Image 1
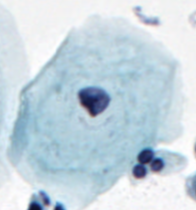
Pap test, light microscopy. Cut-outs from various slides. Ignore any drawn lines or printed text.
Finding: superficial squamous cell(s)
Category: normal cellular component
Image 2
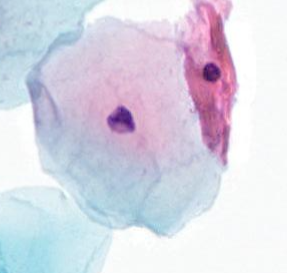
Finding: intermediate squamous cell(s)
Category: normal cellular component
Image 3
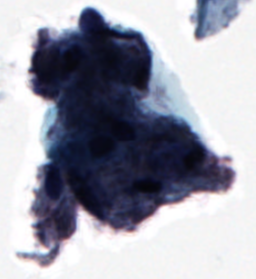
Finding: endocervical cell(s)
Category: normal cellular component
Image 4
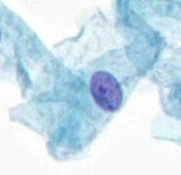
Finding: intermediate squamous cell(s)
Category: normal cellular component